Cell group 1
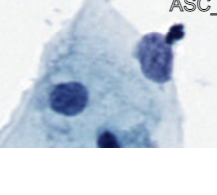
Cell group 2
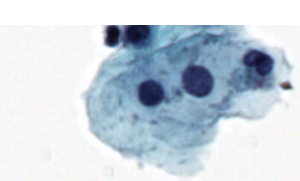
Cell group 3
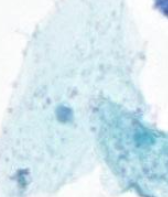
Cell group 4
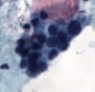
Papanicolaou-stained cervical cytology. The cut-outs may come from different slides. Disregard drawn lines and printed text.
Cell group 1: intermediate squamous cell(s)
Cell group 2: intermediate squamous cell(s)
Cell group 3: Gardnerella vaginalis (shift in flora suggestive of bacterial vaginosis)
Cell group 4: atypical endocervical cells, favor neoplastic